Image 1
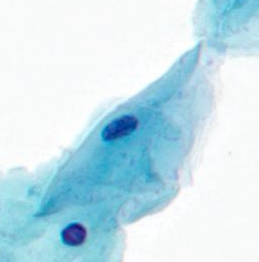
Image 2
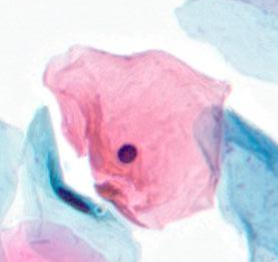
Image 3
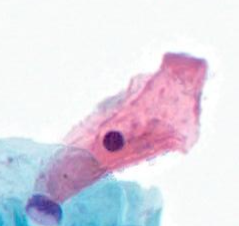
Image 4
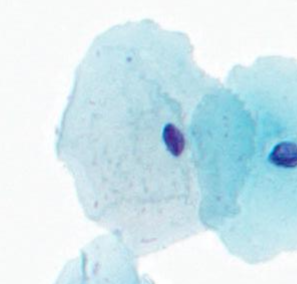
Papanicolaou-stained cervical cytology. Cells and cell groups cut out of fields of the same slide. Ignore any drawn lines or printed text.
{"image_1": "superficial squamous cell(s)", "image_2": "superficial squamous cell(s)", "image_3": "superficial squamous cell(s)", "image_4": "intermediate squamous cell(s)"}